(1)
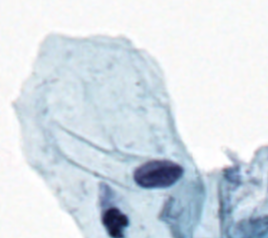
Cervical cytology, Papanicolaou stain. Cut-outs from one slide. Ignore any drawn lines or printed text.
Seen here: intermediate squamous cell(s) (category: normal cellular component).
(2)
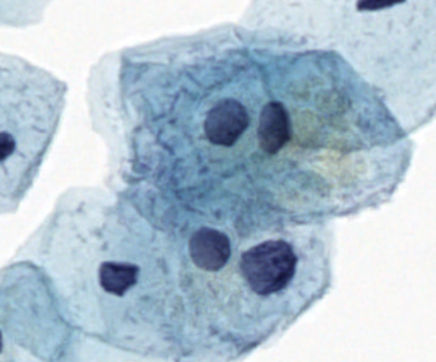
Seen here: atypical squamous cells of undetermined significance (ASC-US) (category: epithelial cell abnormality, squamous).
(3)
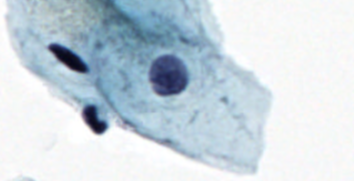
This shows intermediate squamous cell(s).
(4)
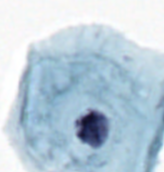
Read as intermediate squamous cell(s).
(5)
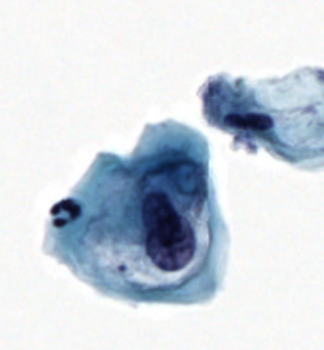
Read as low-grade squamous intraepithelial lesion (LSIL).